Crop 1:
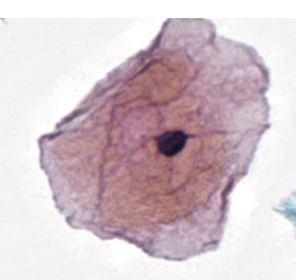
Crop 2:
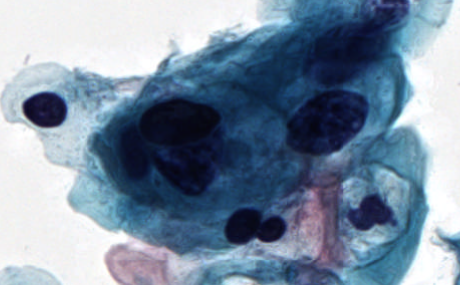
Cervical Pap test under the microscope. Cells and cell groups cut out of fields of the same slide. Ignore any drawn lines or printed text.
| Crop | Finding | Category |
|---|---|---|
| 1 | superficial squamous cell(s) | normal cellular component |
| 2 | low-grade squamous intraepithelial lesion (LSIL) | epithelial cell abnormality, squamous |